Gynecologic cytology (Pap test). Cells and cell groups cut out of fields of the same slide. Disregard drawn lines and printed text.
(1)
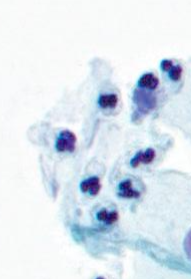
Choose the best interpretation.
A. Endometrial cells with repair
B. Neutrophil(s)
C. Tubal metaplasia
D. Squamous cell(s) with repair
B. Neutrophil(s)
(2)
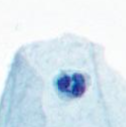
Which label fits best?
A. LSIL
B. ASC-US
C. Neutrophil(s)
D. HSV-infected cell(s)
C. Neutrophil(s)